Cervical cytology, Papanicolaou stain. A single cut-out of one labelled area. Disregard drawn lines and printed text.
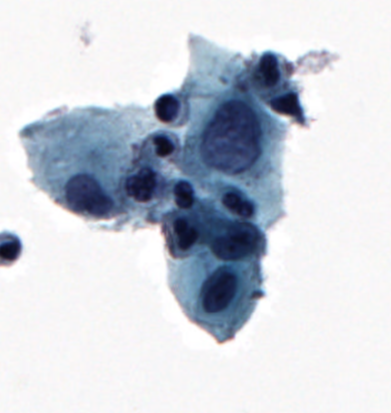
Read as ASC-H.